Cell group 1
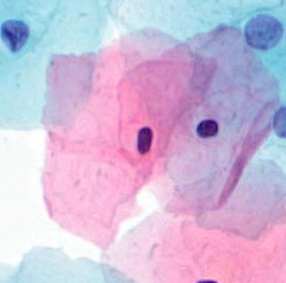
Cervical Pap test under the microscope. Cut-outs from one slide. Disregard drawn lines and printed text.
Read as superficial squamous cell(s).
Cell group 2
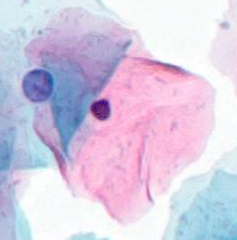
Interpretation: superficial squamous cell(s).
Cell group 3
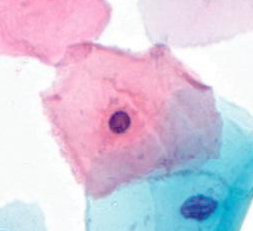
This shows superficial squamous cell(s).
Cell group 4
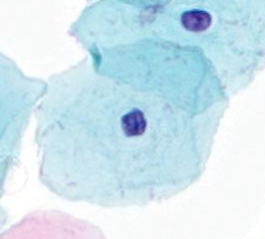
The finding here is intermediate squamous cell(s).
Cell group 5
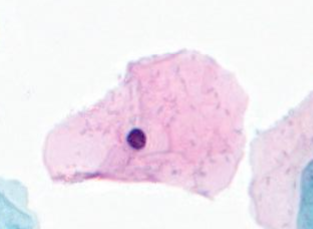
Read as superficial squamous cell(s).
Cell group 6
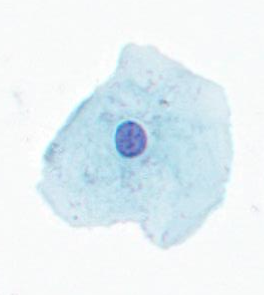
Intermediate squamous cell(s).